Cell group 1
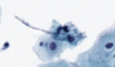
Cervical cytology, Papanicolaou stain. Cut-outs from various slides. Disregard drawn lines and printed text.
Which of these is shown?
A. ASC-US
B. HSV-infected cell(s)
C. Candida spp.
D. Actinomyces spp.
C. Candida spp.
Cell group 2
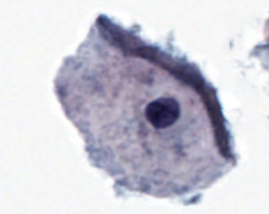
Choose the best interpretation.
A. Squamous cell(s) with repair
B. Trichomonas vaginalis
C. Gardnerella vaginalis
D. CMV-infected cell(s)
C. Gardnerella vaginalis